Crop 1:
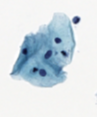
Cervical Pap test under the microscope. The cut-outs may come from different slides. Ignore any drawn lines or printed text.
Finding: intermediate squamous cell(s)
Category: normal cellular component
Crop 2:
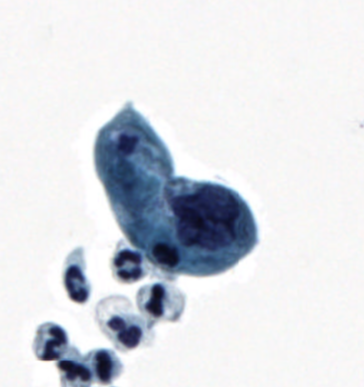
Finding: low-grade squamous intraepithelial lesion (LSIL)
Category: epithelial cell abnormality, squamous
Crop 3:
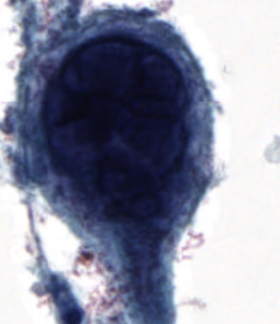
Finding: cellular changes consistent with herpes simplex virus
Category: organism
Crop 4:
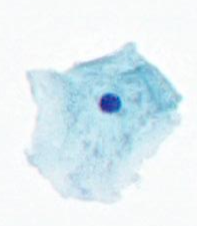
Finding: intermediate squamous cell(s)
Category: normal cellular component